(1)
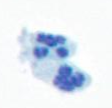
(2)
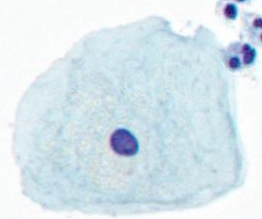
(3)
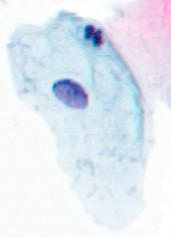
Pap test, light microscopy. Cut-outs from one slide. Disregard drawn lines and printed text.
Image 1: polymorphonuclear neutrophil(s)
Image 2: intermediate squamous cell(s)
Image 3: intermediate squamous cell(s)